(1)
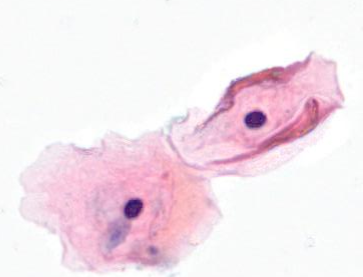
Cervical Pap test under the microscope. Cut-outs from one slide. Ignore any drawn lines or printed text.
{"finding": "superficial squamous cell(s)", "category": "normal cellular component"}
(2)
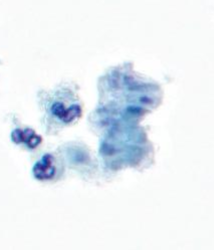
{"finding": "Trichomonas vaginalis", "category": "organism"}
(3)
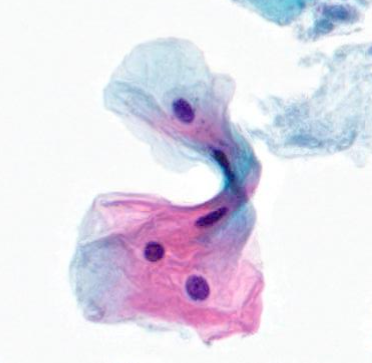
{"finding": "superficial squamous cell(s)", "category": "normal cellular component"}
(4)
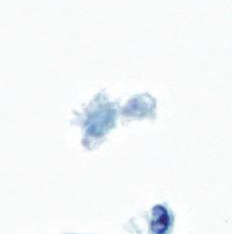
{"finding": "Trichomonas vaginalis", "category": "organism"}
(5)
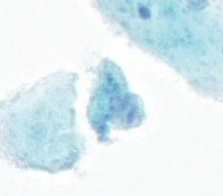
{"finding": "Trichomonas vaginalis", "category": "organism"}
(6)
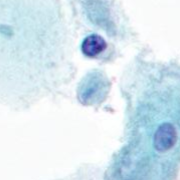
{"finding": "Trichomonas vaginalis", "category": "organism"}